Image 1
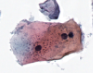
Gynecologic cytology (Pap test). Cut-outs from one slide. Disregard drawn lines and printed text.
{"finding": "superficial squamous cell(s)", "category": "normal cellular component"}
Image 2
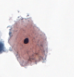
{"finding": "superficial squamous cell(s)", "category": "normal cellular component"}
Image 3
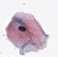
{"finding": "superficial squamous cell(s)", "category": "normal cellular component"}
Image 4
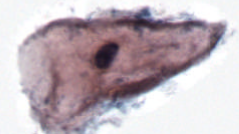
{"finding": "superficial squamous cell(s)", "category": "normal cellular component"}